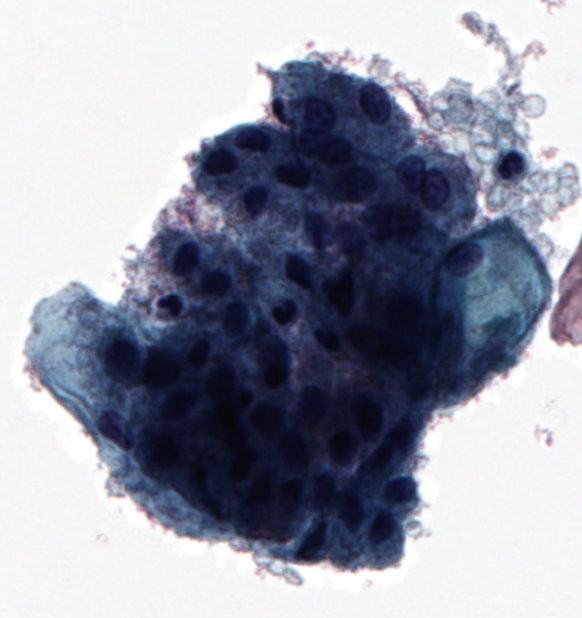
Papanicolaou-stained cervical cytology.
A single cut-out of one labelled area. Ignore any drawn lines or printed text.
Endocervical cell(s).